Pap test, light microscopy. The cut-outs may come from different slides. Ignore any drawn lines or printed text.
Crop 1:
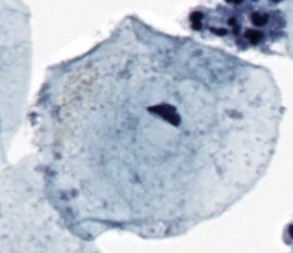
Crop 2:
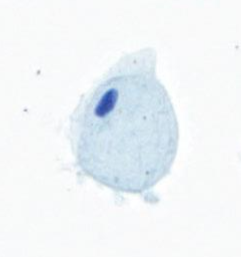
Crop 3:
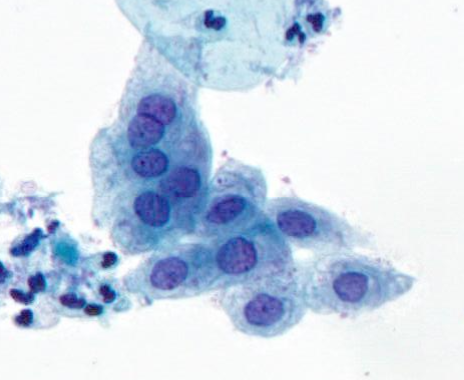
Crop 1: superficial squamous cell(s)
Crop 2: superficial squamous cell(s)
Crop 3: squamous metaplasia